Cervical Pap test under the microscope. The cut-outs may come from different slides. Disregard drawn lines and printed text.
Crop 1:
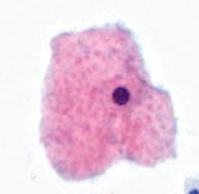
Seen here: superficial squamous cell(s) (category: normal cellular component).
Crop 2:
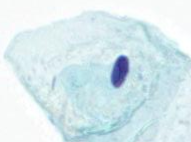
The finding here is intermediate squamous cell(s).
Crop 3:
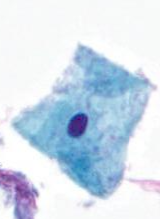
The finding here is superficial squamous cell(s).
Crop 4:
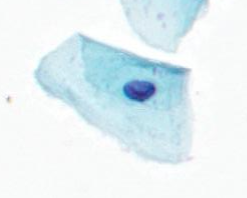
This shows intermediate squamous cell(s).
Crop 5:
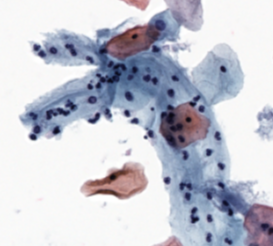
This shows neutrophil(s).
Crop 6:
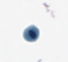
Seen here: basal cell(s) (category: normal cellular component).